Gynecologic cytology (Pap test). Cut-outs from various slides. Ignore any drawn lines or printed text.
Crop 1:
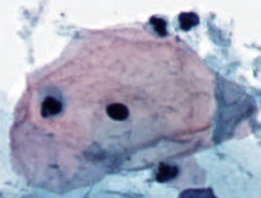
This shows superficial squamous cell(s).
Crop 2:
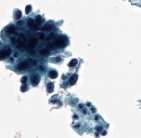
Read as high-grade squamous intraepithelial lesion (HSIL).